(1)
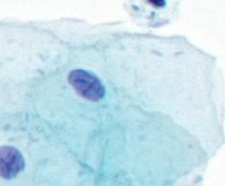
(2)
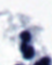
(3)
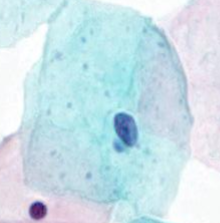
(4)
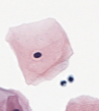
Gynecologic cytology (Pap test).
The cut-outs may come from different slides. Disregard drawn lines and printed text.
Image 1: intermediate squamous cell(s)
Image 2: polymorphonuclear neutrophil(s)
Image 3: intermediate squamous cell(s)
Image 4: superficial squamous cell(s)